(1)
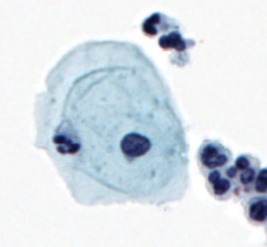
Papanicolaou-stained cervical cytology.
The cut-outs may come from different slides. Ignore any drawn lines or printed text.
Read as intermediate squamous cell(s).
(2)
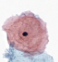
Read as superficial squamous cell(s).
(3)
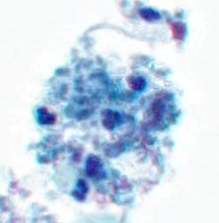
Polymorphonuclear neutrophil(s).
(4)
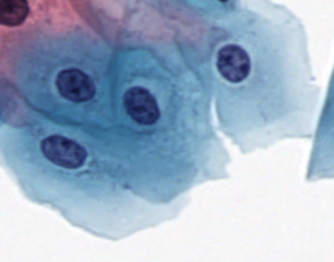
Seen here: intermediate squamous cell(s) (category: normal cellular component).
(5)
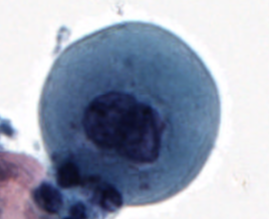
ASC-US. Category: epithelial cell abnormality, squamous.